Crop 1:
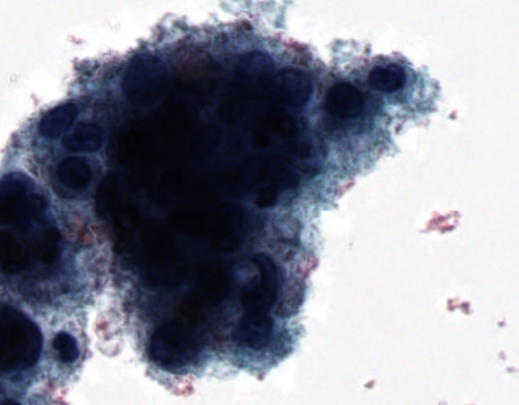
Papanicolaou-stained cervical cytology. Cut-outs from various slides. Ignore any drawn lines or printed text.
Squamous cell carcinoma (SCC). Category: epithelial cell abnormality, squamous.
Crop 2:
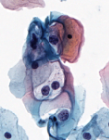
Low-grade squamous intraepithelial lesion (LSIL). Category: epithelial cell abnormality, squamous.
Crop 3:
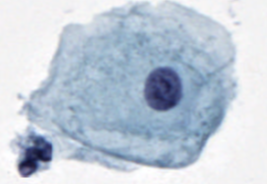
This shows intermediate squamous cell(s).
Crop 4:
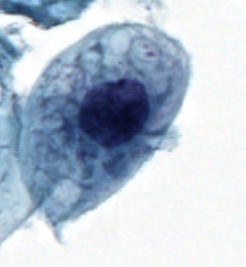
Interpretation: squamous metaplasia.
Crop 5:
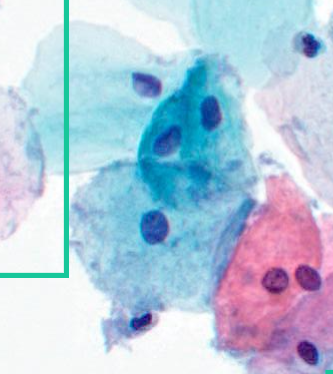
Superficial squamous cell(s). Category: normal cellular component.